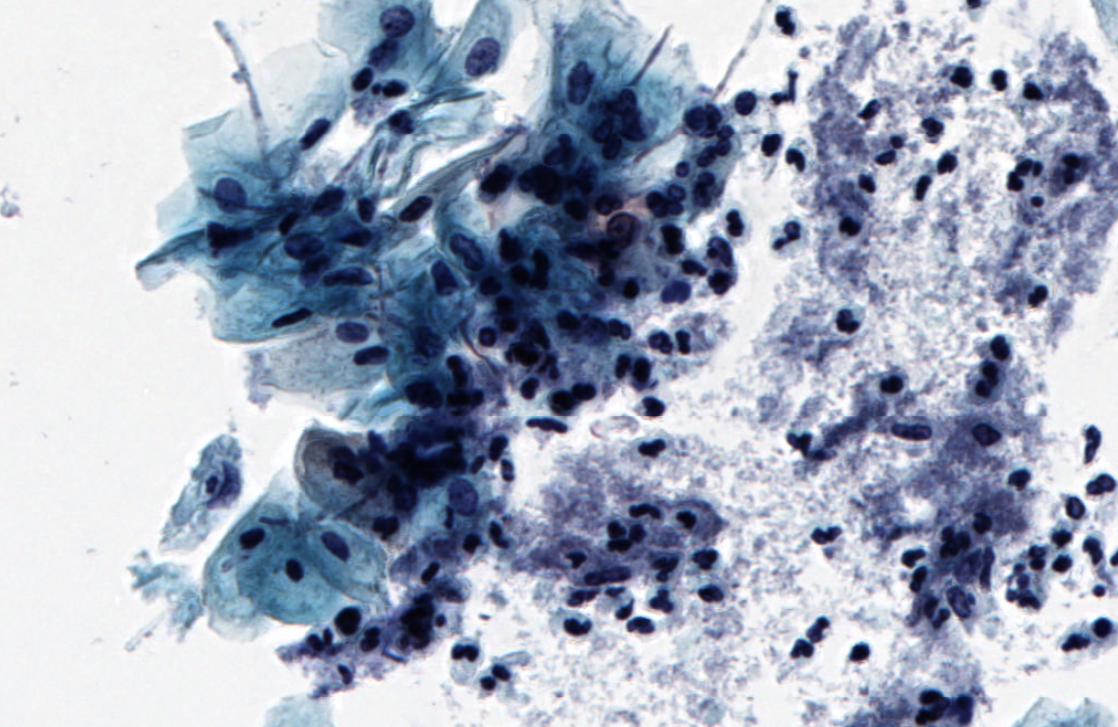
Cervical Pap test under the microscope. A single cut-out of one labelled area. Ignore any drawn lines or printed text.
{"finding": "Candida spp.", "category": "organism"}